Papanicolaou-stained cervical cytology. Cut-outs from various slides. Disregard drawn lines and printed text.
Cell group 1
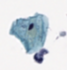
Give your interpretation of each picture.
Read as superficial squamous cell(s).
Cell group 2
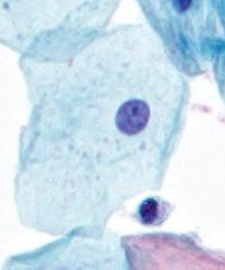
Read as intermediate squamous cell(s).
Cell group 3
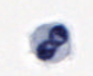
Read as polymorphonuclear neutrophil(s).
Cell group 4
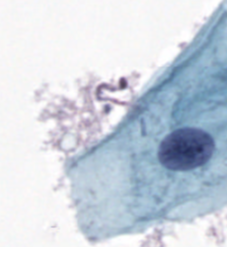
Intermediate squamous cell(s). Category: normal cellular component.
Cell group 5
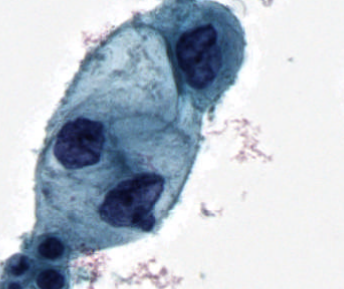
Low-grade squamous intraepithelial lesion (LSIL). Category: epithelial cell abnormality, squamous.